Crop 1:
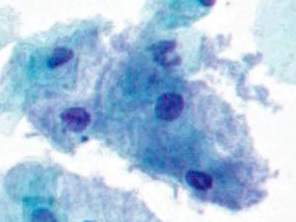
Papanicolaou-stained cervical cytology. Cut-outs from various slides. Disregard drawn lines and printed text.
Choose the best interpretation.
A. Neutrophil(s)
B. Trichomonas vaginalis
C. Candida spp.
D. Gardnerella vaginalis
D. Gardnerella vaginalis
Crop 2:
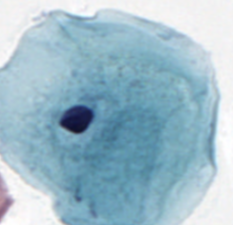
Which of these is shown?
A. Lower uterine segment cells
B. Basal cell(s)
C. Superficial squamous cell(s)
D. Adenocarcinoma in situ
C. Superficial squamous cell(s)
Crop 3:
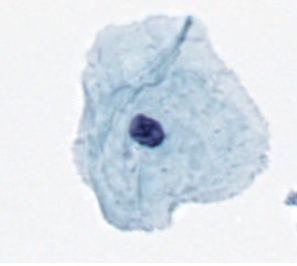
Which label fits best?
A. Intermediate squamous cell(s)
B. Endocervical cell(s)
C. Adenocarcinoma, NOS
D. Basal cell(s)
A. Intermediate squamous cell(s)